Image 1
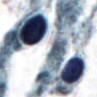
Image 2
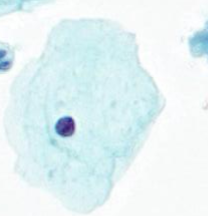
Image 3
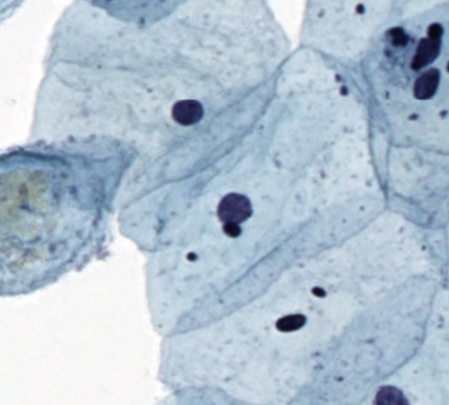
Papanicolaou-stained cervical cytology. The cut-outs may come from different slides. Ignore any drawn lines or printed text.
Image 1: atypical glandular cells, NOS
Image 2: superficial squamous cell(s)
Image 3: intermediate squamous cell(s)